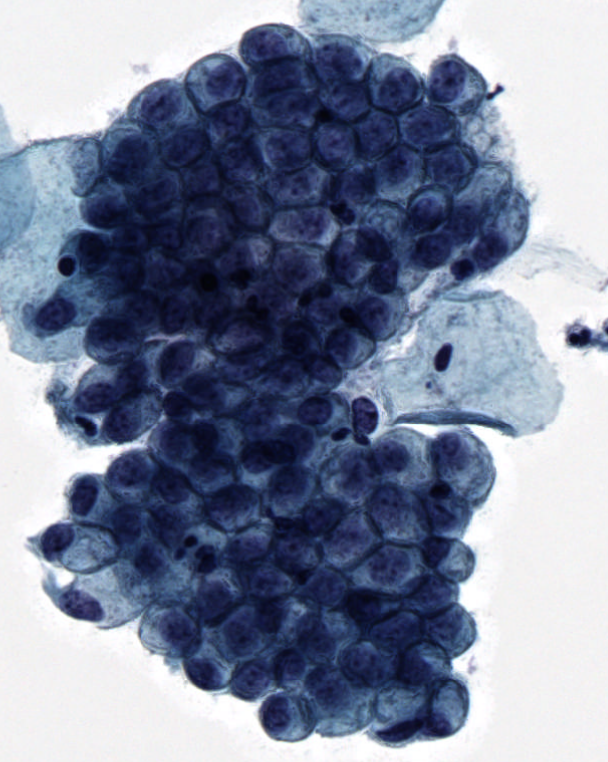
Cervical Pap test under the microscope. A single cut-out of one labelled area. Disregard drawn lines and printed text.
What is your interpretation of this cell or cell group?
Endocervical glandular cell(s).